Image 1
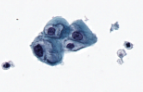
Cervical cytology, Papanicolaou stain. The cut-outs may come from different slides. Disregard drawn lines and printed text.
{"finding": "LSIL", "category": "epithelial cell abnormality, squamous"}
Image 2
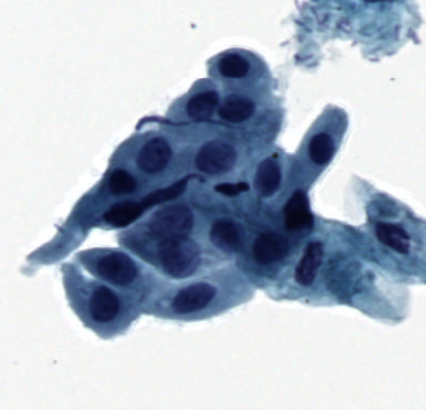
{"finding": "squamous metaplasia", "category": "non-neoplastic finding"}
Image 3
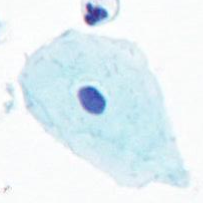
{"finding": "intermediate squamous cell(s)", "category": "normal cellular component"}
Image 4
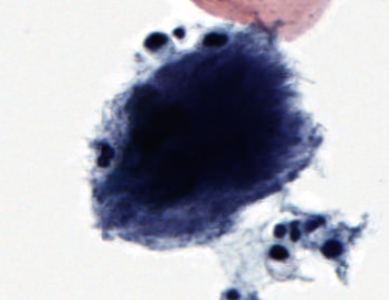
{"finding": "Actinomyces spp.", "category": "organism"}
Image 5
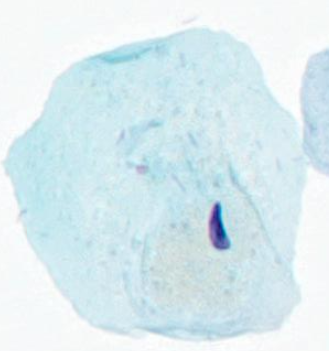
{"finding": "superficial squamous cell(s)", "category": "normal cellular component"}
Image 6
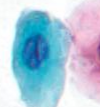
{"finding": "squamous metaplasia", "category": "non-neoplastic finding"}